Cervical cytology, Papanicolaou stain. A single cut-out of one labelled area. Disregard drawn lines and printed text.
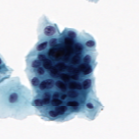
The finding here is high-grade squamous intraepithelial lesion (HSIL).